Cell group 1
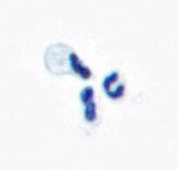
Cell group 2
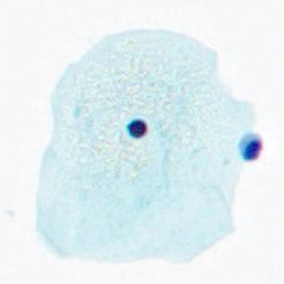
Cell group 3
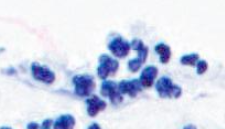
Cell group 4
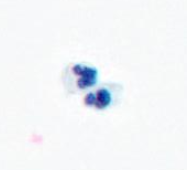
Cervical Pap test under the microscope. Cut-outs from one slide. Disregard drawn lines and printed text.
Cell group 1: neutrophil(s)
Cell group 2: superficial squamous cell(s)
Cell group 3: neutrophil(s)
Cell group 4: neutrophil(s)